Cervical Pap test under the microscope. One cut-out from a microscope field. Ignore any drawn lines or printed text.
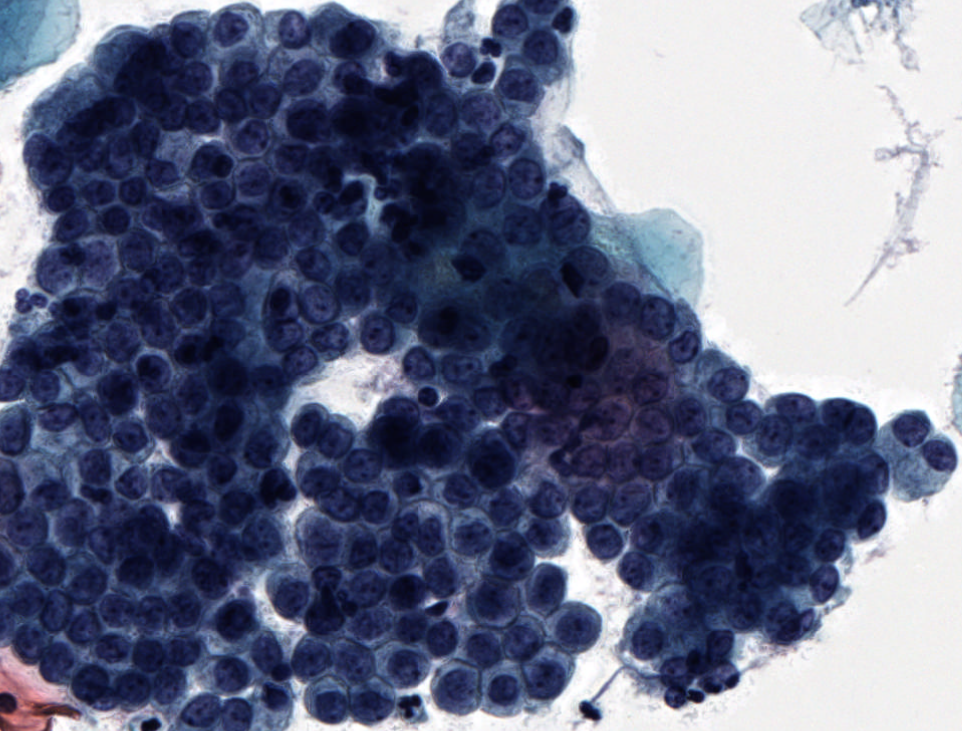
Read as endocervical glandular cell(s).